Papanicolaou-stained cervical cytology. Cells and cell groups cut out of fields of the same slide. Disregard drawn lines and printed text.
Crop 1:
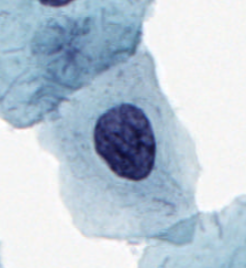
{"finding": "LSIL", "category": "epithelial cell abnormality, squamous"}
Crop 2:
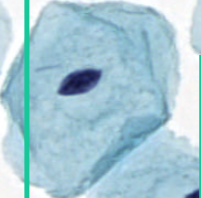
{"finding": "intermediate squamous cell(s)", "category": "normal cellular component"}
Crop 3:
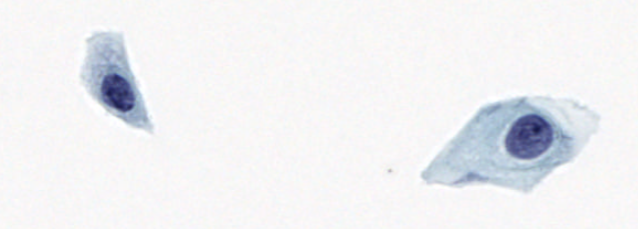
{"finding": "parabasal cell(s)", "category": "normal cellular component"}
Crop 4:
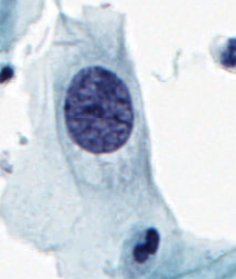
{"finding": "LSIL", "category": "epithelial cell abnormality, squamous"}
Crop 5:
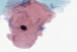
{"finding": "superficial squamous cell(s)", "category": "normal cellular component"}